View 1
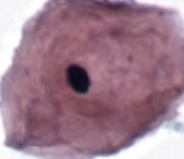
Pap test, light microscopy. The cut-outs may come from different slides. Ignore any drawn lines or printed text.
Superficial squamous cell(s). Category: normal cellular component.
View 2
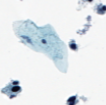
Superficial squamous cell(s).
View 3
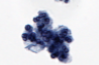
The finding here is neutrophil(s).
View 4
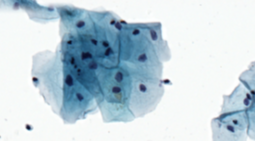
Read as intermediate squamous cell(s).
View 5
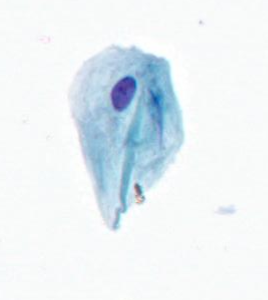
This shows intermediate squamous cell(s).
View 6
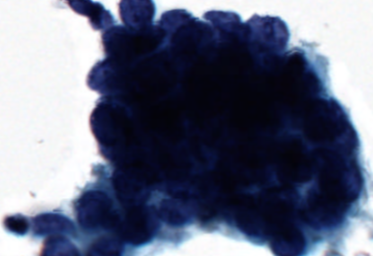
Interpretation: endocervical adenocarcinoma.